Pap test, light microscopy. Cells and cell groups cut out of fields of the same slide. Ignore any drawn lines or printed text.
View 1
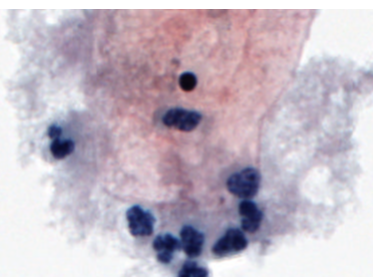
The finding here is superficial squamous cell(s).
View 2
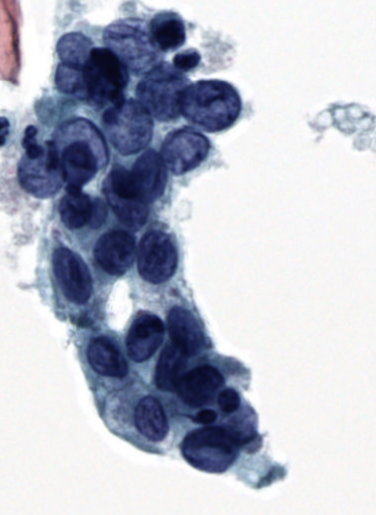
Read as endometrial cells.
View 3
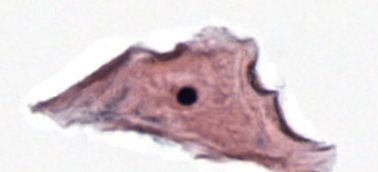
Superficial squamous cell(s). Category: normal cellular component.
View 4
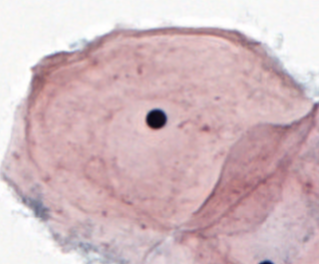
Superficial squamous cell(s).
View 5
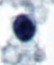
Read as lymphocyte(s).
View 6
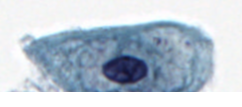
Intermediate squamous cell(s). Category: normal cellular component.